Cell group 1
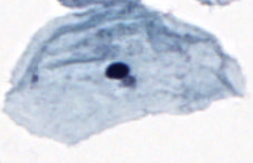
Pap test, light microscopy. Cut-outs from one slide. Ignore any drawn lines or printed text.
{"finding": "superficial squamous cell(s)", "category": "normal cellular component"}
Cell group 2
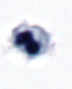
{"finding": "neutrophil(s)"}
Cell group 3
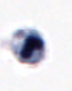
{"finding": "neutrophil(s)"}